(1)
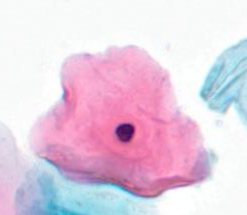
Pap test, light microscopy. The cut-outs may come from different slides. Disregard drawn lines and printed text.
This shows superficial squamous cell(s).
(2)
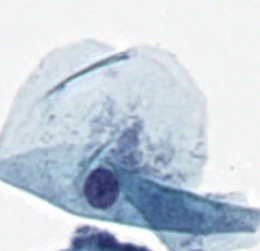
Seen here: intermediate squamous cell(s) (category: normal cellular component).
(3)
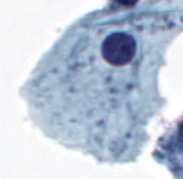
Read as intermediate squamous cell(s).
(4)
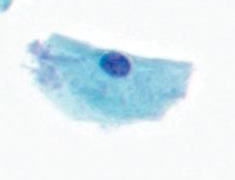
Intermediate squamous cell(s).
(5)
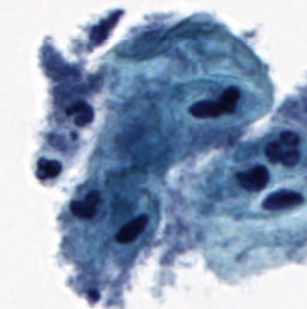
Interpretation: superficial squamous cell(s).